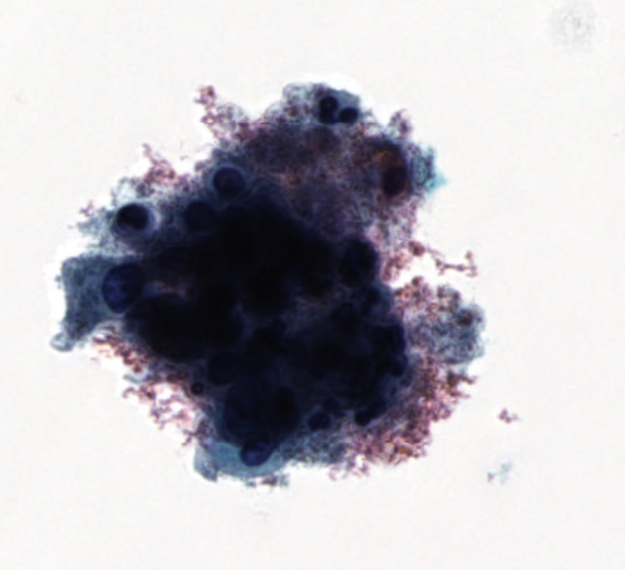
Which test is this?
Gynecologic cytology (Pap test).
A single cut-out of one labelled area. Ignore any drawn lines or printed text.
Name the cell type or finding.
Interpretation: squamous cell carcinoma (SCC).